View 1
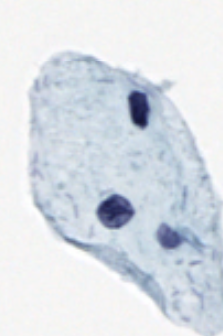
Papanicolaou-stained cervical cytology.
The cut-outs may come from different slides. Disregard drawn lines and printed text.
{"finding": "intermediate squamous cell(s)", "category": "normal cellular component"}
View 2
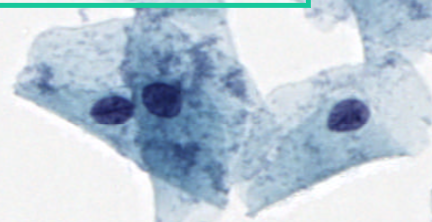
{"finding": "intermediate squamous cell(s)", "category": "normal cellular component"}
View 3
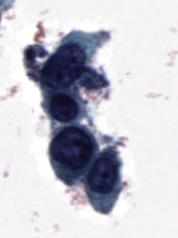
{"finding": "atypical glandular cells, NOS", "category": "epithelial cell abnormality, glandular"}